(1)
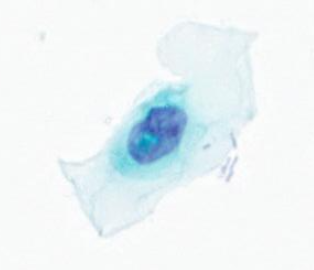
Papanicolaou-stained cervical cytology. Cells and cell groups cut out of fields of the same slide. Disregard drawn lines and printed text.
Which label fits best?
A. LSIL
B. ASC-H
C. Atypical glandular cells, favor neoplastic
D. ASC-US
D. ASC-US
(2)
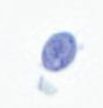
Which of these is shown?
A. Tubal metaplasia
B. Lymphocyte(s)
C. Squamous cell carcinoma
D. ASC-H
B. Lymphocyte(s)
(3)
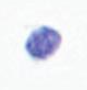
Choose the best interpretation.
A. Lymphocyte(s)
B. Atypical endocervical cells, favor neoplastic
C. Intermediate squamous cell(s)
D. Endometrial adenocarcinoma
A. Lymphocyte(s)